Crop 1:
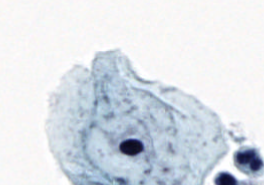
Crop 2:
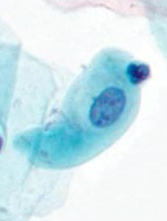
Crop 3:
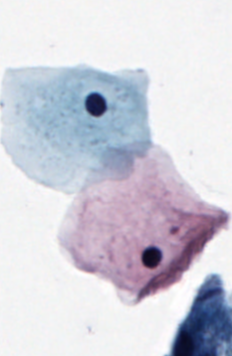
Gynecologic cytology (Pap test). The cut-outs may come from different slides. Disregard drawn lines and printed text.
Crop 1: superficial squamous cell(s)
Crop 2: squamous metaplasia
Crop 3: superficial squamous cell(s)